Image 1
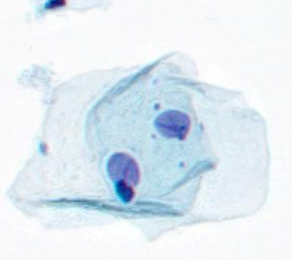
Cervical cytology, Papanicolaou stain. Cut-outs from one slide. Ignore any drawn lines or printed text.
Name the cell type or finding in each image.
Read as intermediate squamous cell(s).
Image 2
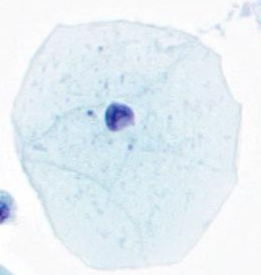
Interpretation: superficial squamous cell(s).
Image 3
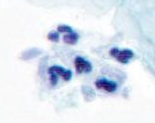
Polymorphonuclear neutrophil(s).
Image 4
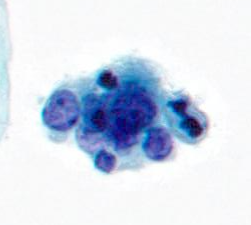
This shows atypical endocervical cells, favor neoplastic.